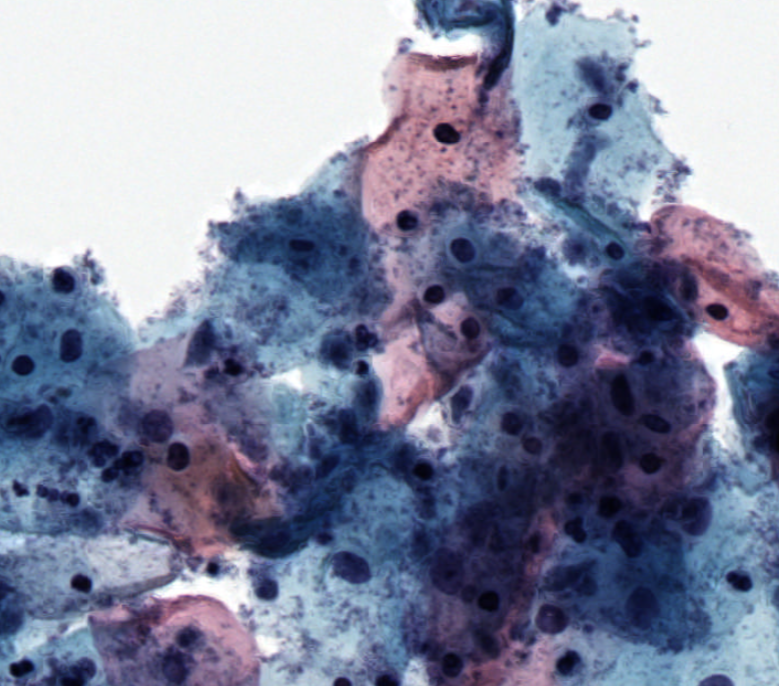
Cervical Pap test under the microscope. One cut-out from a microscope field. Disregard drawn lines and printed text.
Read as Gardnerella vaginalis.